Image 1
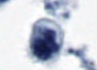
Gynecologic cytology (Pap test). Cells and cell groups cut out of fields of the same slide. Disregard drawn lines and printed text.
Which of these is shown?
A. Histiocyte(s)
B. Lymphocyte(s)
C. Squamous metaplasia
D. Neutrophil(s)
D. Neutrophil(s)
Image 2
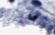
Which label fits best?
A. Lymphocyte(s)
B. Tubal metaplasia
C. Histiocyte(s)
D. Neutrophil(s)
D. Neutrophil(s)
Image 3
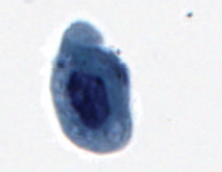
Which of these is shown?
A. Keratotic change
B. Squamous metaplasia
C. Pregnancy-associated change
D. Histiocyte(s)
B. Squamous metaplasia